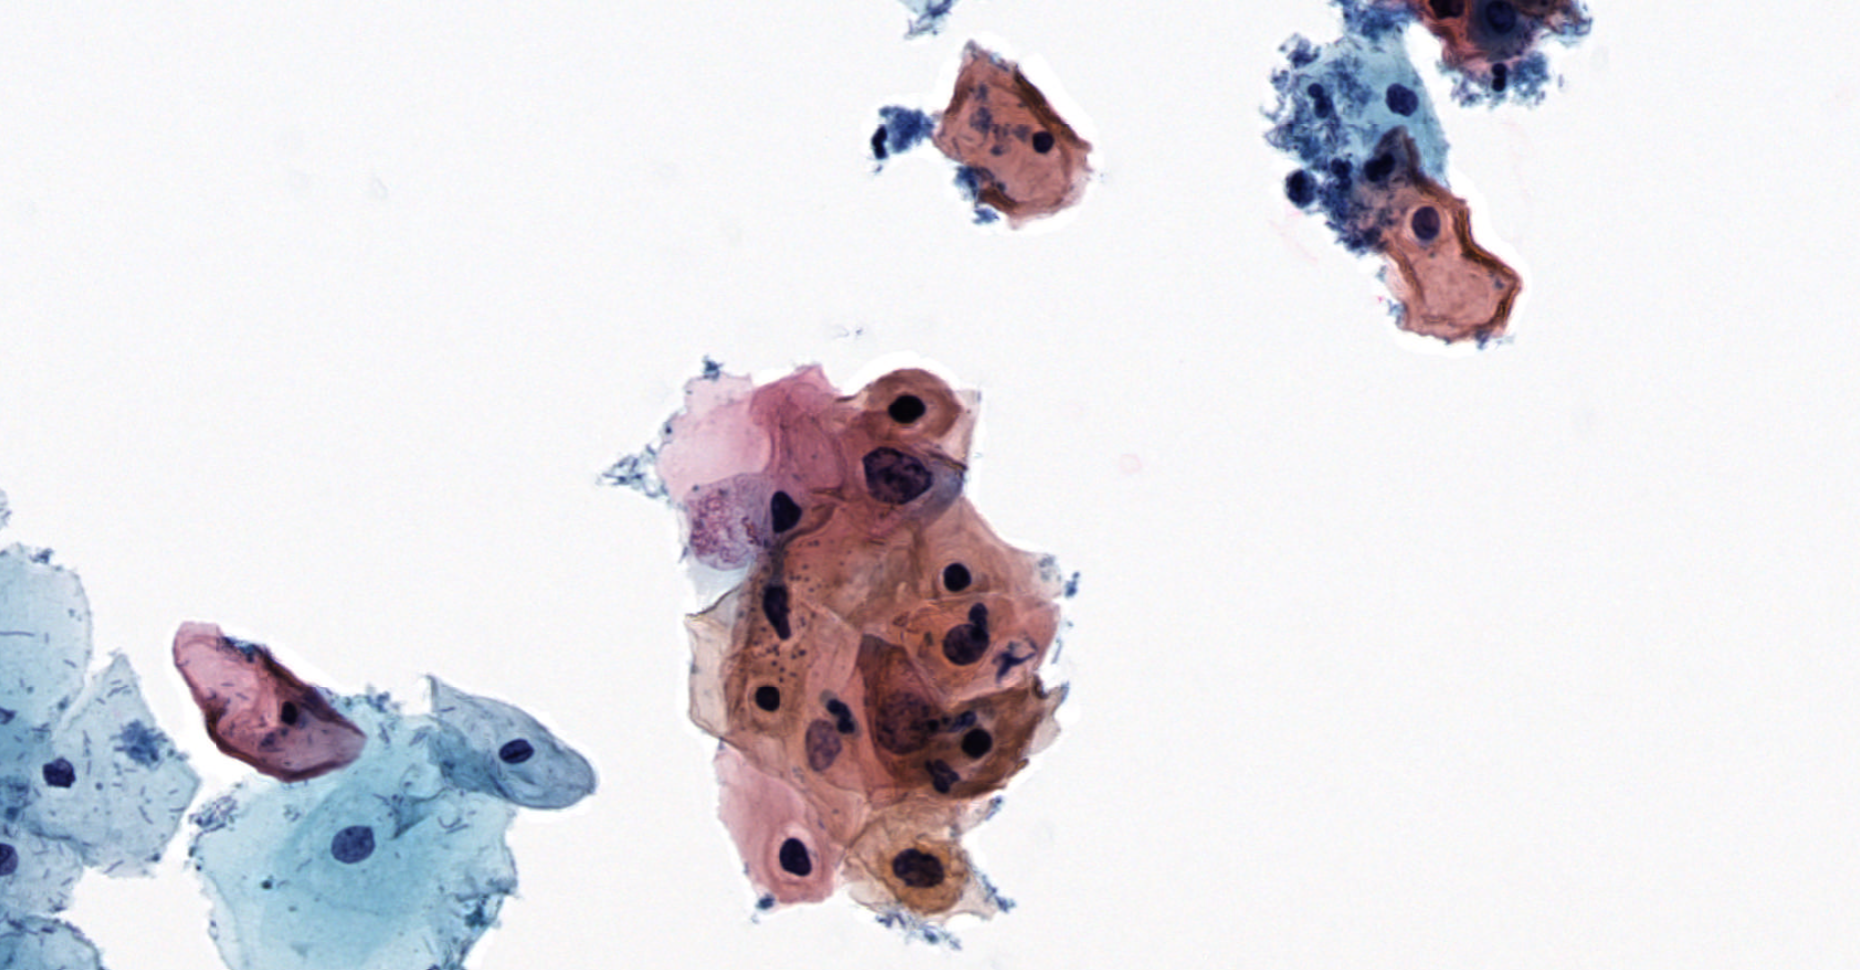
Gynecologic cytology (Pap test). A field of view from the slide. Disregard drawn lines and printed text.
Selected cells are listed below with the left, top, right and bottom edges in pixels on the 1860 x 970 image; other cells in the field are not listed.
1. Low-grade squamous intraepithelial lesion (LSIL): left=566, top=287, right=1143, bottom=963